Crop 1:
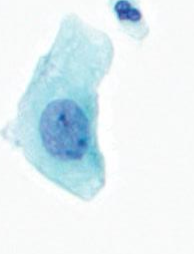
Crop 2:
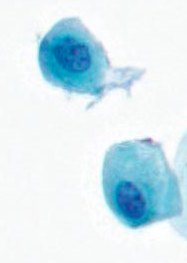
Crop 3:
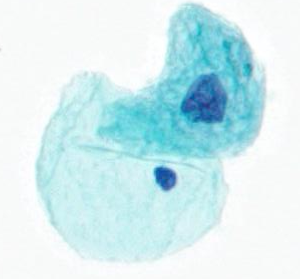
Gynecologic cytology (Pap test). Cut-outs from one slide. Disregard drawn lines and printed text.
Crop 1: squamous metaplasia
Crop 2: squamous metaplasia
Crop 3: ASC-US